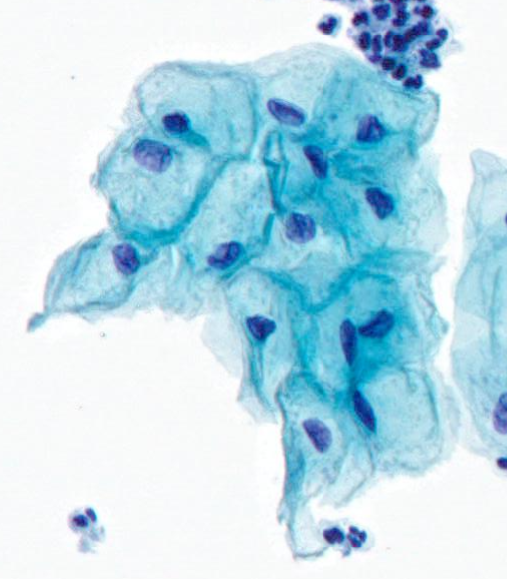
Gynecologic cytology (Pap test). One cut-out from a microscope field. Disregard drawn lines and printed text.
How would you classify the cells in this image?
Interpretation: atypical squamous cells of undetermined significance (ASC-US).